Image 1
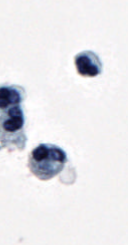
Papanicolaou-stained cervical cytology.
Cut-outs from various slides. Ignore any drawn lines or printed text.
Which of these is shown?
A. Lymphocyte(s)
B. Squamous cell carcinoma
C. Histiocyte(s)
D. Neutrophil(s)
D. Neutrophil(s)
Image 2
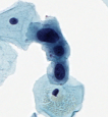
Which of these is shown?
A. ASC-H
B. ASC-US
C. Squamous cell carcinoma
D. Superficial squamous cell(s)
A. ASC-H